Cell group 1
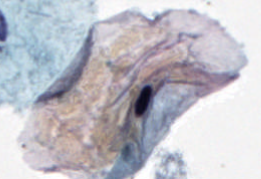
Cervical Pap test under the microscope.
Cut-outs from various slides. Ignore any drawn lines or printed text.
Superficial squamous cell(s).
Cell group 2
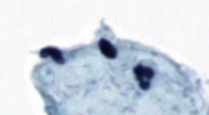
Seen here: superficial squamous cell(s) (category: normal cellular component).
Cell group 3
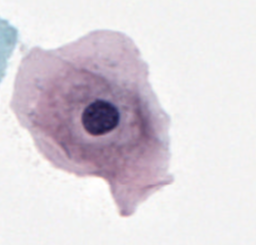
Seen here: intermediate squamous cell(s) (category: normal cellular component).
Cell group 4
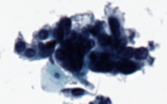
Seen here: endocervical cell(s) (category: normal cellular component).
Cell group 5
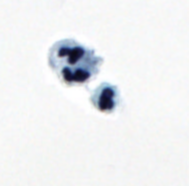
Neutrophil(s).
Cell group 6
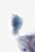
Trichomonas vaginalis.
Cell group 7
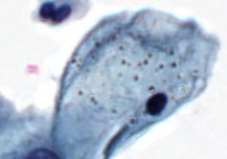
Seen here: superficial squamous cell(s) (category: normal cellular component).
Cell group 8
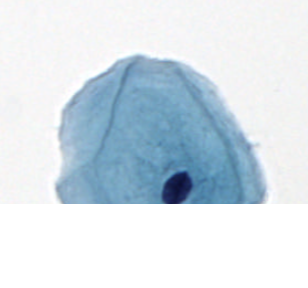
Intermediate squamous cell(s).